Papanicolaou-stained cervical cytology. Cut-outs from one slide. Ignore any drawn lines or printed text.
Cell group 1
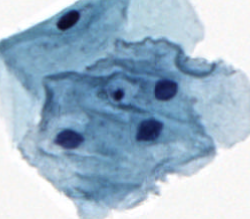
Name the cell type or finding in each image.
Read as superficial squamous cell(s).
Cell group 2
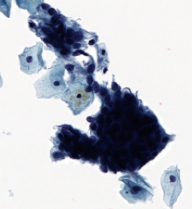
The finding here is high-grade squamous intraepithelial lesion (HSIL).
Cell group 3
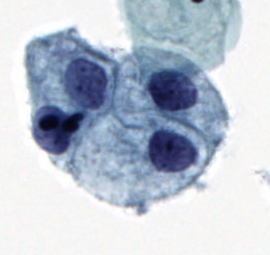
The finding here is LSIL.
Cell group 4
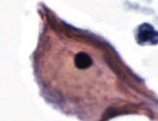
Superficial squamous cell(s). Category: normal cellular component.